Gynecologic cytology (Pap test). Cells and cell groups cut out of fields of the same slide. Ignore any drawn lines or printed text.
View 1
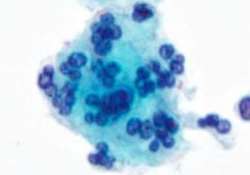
This shows neutrophil(s).
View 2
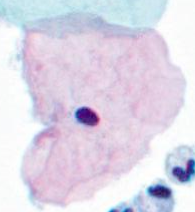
The finding here is superficial squamous cell(s).
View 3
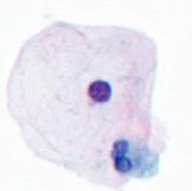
Superficial squamous cell(s).
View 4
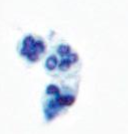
This shows neutrophil(s).
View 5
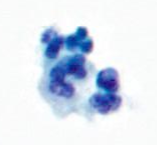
Read as neutrophil(s).